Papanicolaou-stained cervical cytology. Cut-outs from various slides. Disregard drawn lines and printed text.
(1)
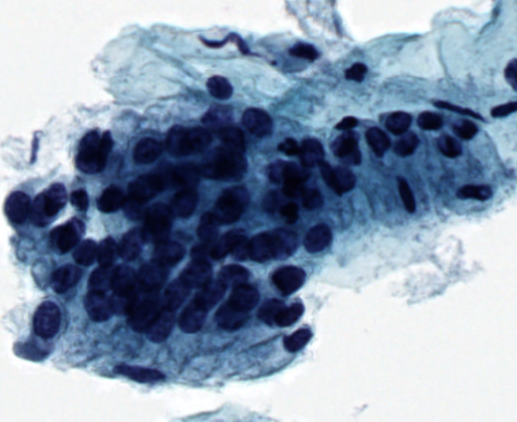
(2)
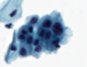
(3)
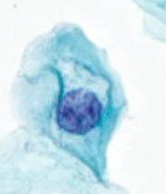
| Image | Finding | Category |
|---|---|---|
| 1 | endocervical cell(s) | normal cellular component |
| 2 | squamous metaplasia | non-neoplastic finding |
| 3 | low-grade squamous intraepithelial lesion (LSIL) | epithelial cell abnormality, squamous |